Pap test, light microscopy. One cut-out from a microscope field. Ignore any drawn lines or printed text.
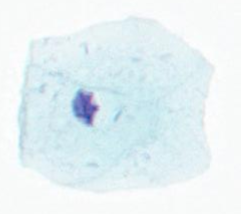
Superficial squamous cell(s). Category: normal cellular component.